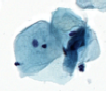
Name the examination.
Papanicolaou-stained cervical cytology.
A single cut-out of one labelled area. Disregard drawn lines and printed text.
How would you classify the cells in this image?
Interpretation: intermediate squamous cell(s).